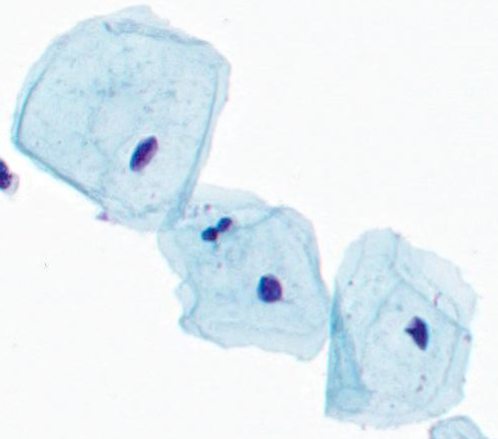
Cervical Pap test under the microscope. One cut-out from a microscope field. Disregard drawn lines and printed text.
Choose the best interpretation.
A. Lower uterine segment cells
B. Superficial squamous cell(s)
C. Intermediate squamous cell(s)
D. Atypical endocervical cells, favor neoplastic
C. Intermediate squamous cell(s)